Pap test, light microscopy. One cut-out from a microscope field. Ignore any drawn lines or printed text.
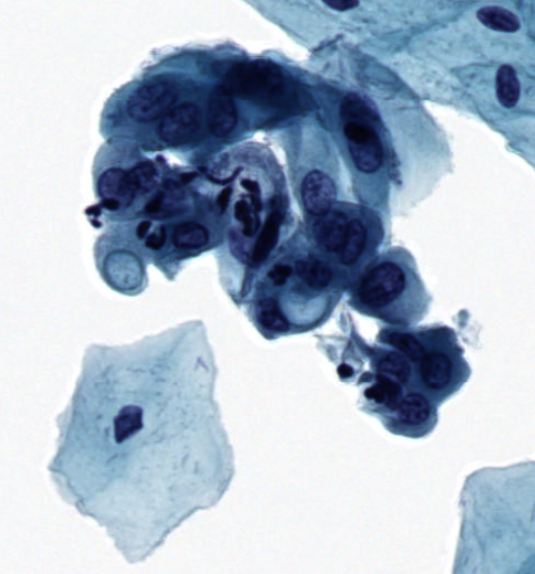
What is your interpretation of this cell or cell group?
ASC-H. Category: epithelial cell abnormality, squamous.